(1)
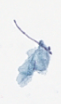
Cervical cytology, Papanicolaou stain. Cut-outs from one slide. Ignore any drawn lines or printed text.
Interpretation: Candida spp.
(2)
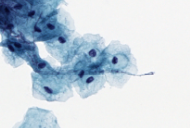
The finding here is Candida spp.
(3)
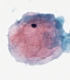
The finding here is superficial squamous cell(s).
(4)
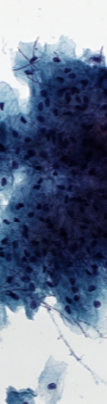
Candida spp.
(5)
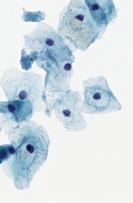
Intermediate squamous cell(s). Category: normal cellular component.